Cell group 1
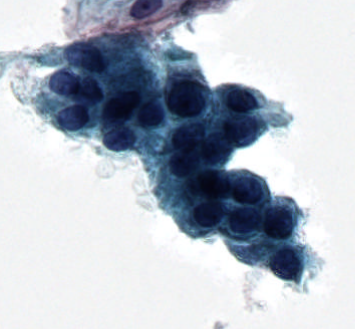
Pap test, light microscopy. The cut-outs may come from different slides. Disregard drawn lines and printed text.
Finding: endocervical cell(s)
Category: normal cellular component
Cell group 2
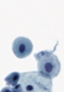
Finding: squamous metaplasia
Category: non-neoplastic finding
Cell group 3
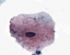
Finding: superficial squamous cell(s)
Category: normal cellular component
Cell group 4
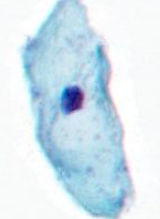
Finding: superficial squamous cell(s)
Category: normal cellular component